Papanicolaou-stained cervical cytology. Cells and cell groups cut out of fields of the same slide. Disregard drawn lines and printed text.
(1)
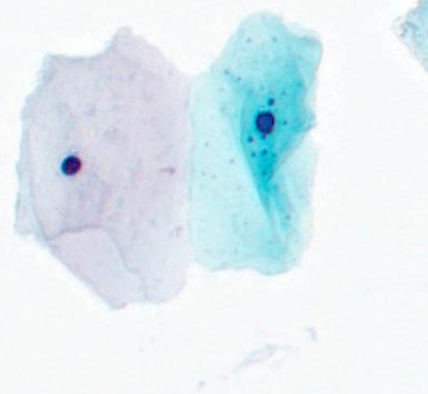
Finding: superficial squamous cell(s)
Category: normal cellular component
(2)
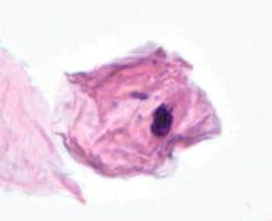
Finding: superficial squamous cell(s)
Category: normal cellular component
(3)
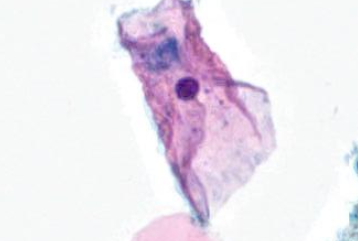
Finding: superficial squamous cell(s)
Category: normal cellular component
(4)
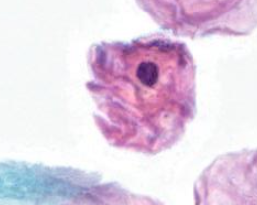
Finding: superficial squamous cell(s)
Category: normal cellular component
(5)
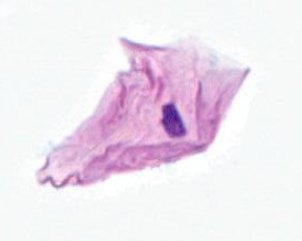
Finding: superficial squamous cell(s)
Category: normal cellular component